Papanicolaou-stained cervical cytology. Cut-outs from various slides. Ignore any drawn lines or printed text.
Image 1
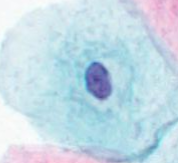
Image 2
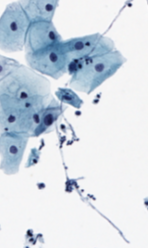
Image 1: intermediate squamous cell(s)
Image 2: Candida spp.